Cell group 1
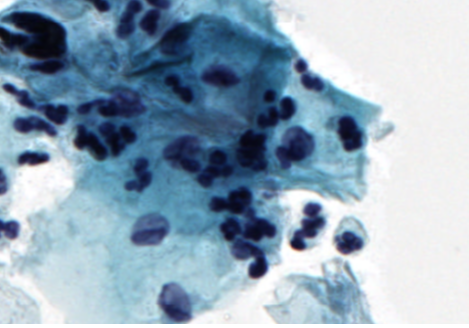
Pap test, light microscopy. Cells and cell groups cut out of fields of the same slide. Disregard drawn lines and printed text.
The finding here is intermediate squamous cell(s).
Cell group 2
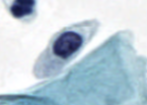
Read as endocervical cell(s).
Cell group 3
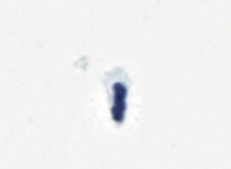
Seen here: endocervical cell(s) (category: normal cellular component).
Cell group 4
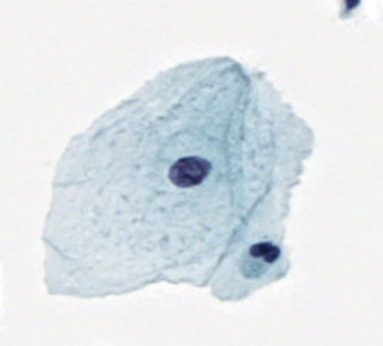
Intermediate squamous cell(s).
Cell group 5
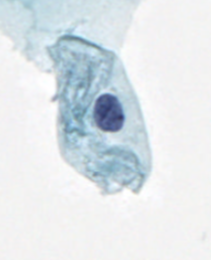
Seen here: intermediate squamous cell(s) (category: normal cellular component).